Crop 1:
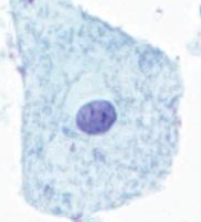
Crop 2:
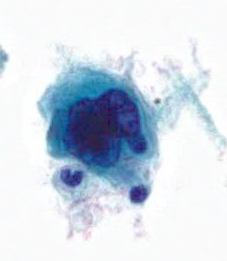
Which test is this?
Pap test, light microscopy.
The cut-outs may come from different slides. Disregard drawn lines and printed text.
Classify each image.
Crop 1: shift in flora suggestive of bacterial vaginosis
Crop 2: squamous cell carcinoma (SCC)